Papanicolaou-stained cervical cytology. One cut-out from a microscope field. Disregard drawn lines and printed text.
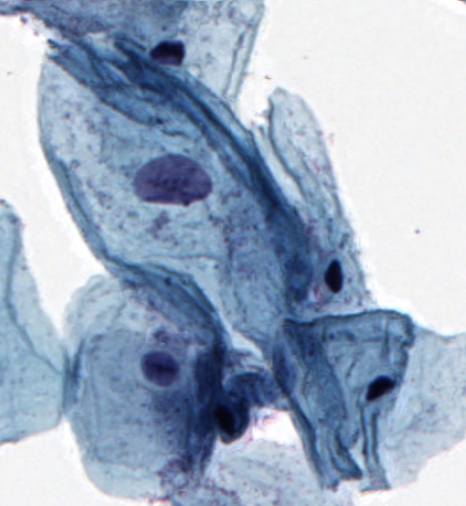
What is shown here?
Interpretation: intermediate squamous cell(s).